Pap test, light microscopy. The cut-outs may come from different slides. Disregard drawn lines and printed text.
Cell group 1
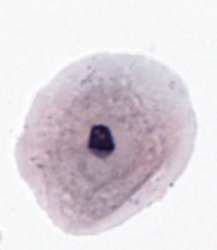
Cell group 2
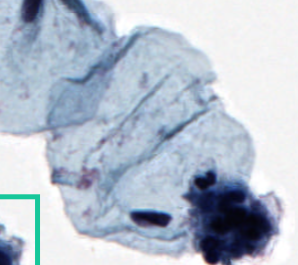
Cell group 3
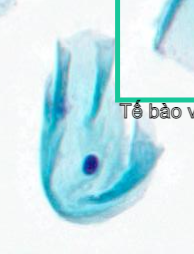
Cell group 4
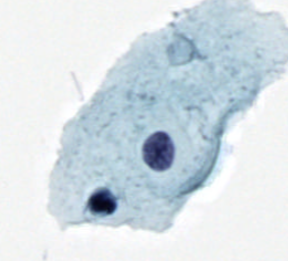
Cell group 1: superficial squamous cell(s)
Cell group 2: superficial squamous cell(s)
Cell group 3: superficial squamous cell(s)
Cell group 4: intermediate squamous cell(s)